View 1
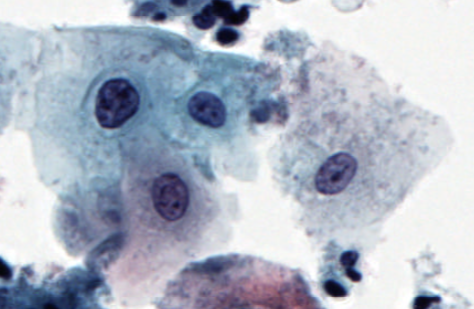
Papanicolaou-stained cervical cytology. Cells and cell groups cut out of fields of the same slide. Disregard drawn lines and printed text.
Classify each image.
Squamous cell(s) with repair.
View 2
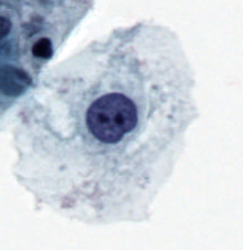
The finding here is intermediate squamous cell(s).
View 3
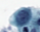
This shows basal cell(s).
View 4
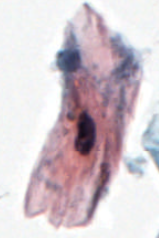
Read as superficial squamous cell(s).
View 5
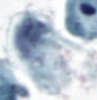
The finding here is Trichomonas vaginalis.
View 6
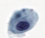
Read as parabasal cell(s).
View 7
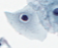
The finding here is squamous cell(s) with a perinuclear halo.
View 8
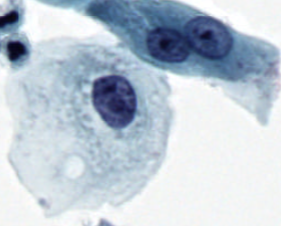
Squamous cell(s) with repair. Category: non-neoplastic finding.